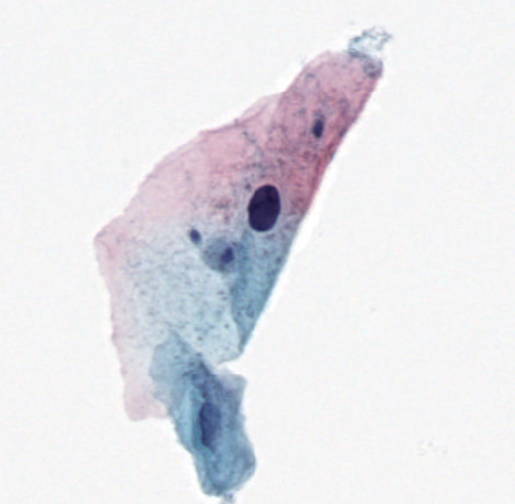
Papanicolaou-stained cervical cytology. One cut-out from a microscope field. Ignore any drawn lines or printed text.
Finding: shift in flora suggestive of bacterial vaginosis
Category: organism